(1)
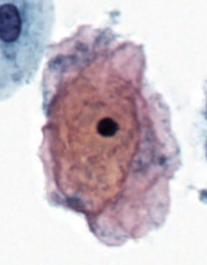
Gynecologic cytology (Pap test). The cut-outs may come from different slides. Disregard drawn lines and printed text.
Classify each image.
Superficial squamous cell(s). Category: normal cellular component.
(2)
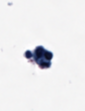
Interpretation: atypical squamous cells, cannot exclude HSIL (ASC-H).
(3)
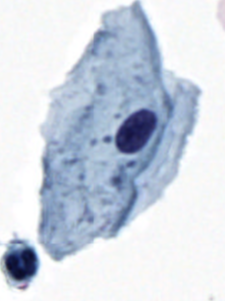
Intermediate squamous cell(s). Category: normal cellular component.
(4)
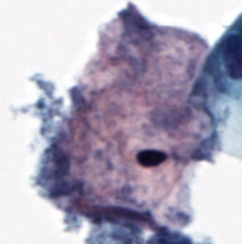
Shift in flora suggestive of bacterial vaginosis. Category: organism.
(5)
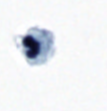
Interpretation: polymorphonuclear neutrophil(s).
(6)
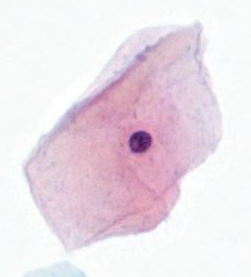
Superficial squamous cell(s). Category: normal cellular component.